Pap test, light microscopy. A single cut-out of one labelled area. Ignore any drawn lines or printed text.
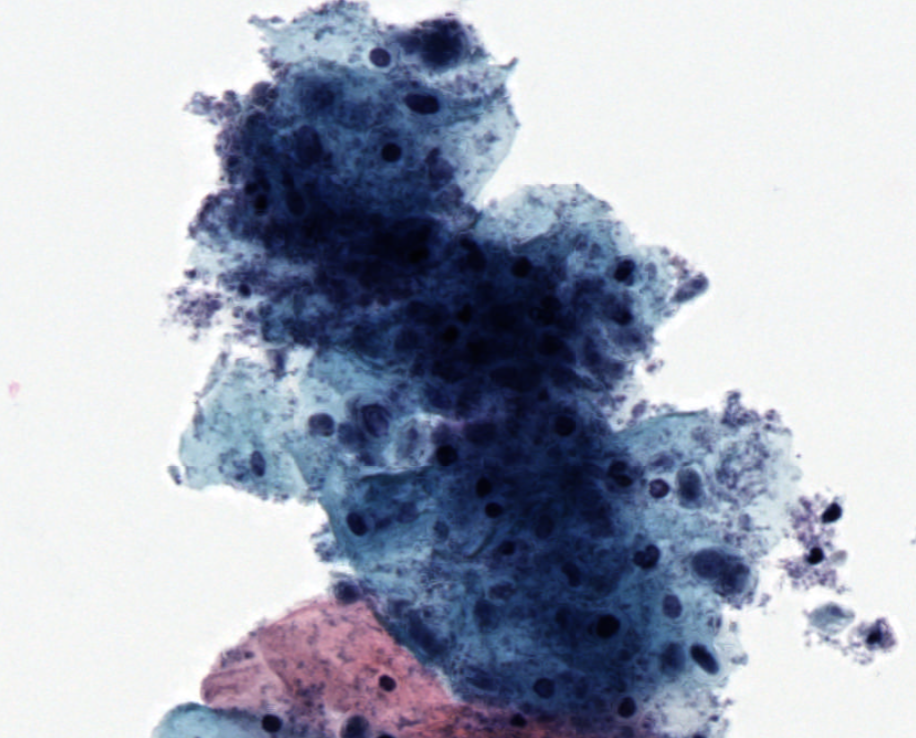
This shows Gardnerella vaginalis.